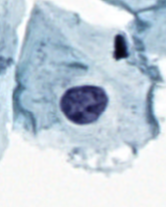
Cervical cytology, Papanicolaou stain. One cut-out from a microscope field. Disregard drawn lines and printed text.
The finding here is intermediate squamous cell(s).